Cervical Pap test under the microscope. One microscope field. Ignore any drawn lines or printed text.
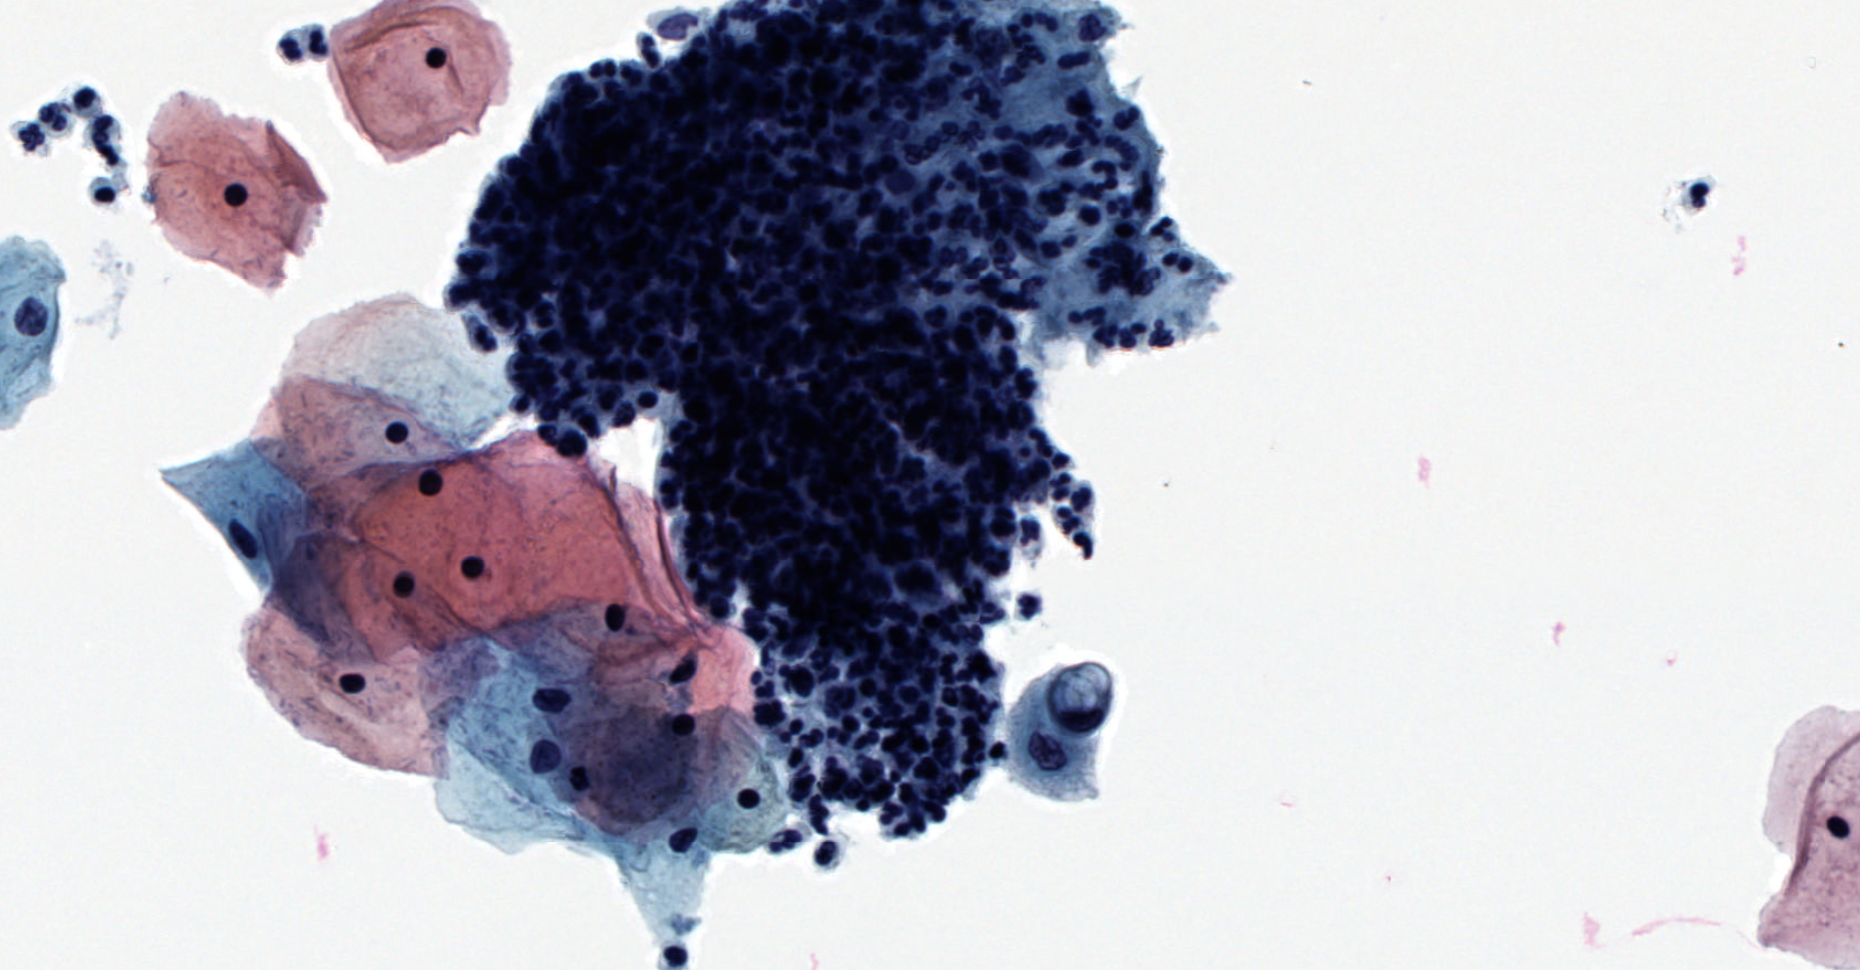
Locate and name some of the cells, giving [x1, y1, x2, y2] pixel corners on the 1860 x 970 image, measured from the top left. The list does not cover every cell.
Superficial squamous cell(s) at [61, 340, 540, 746]
Superficial squamous cell(s) at [107, 73, 336, 281]
Superficial squamous cell(s) at [306, 0, 505, 154]
Superficial squamous cell(s) at [625, 705, 828, 864]